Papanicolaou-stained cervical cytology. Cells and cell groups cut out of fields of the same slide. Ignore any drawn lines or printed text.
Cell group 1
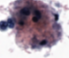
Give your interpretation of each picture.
Shift in flora suggestive of bacterial vaginosis.
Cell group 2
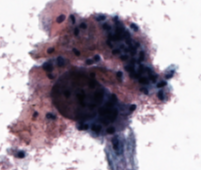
This shows shift in flora suggestive of bacterial vaginosis.
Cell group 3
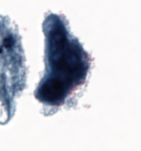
Interpretation: HSV-infected cell(s).
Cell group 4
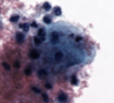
The finding here is shift in flora suggestive of bacterial vaginosis.
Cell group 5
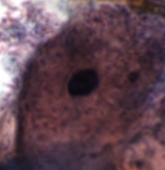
Seen here: superficial squamous cell(s) (category: normal cellular component).
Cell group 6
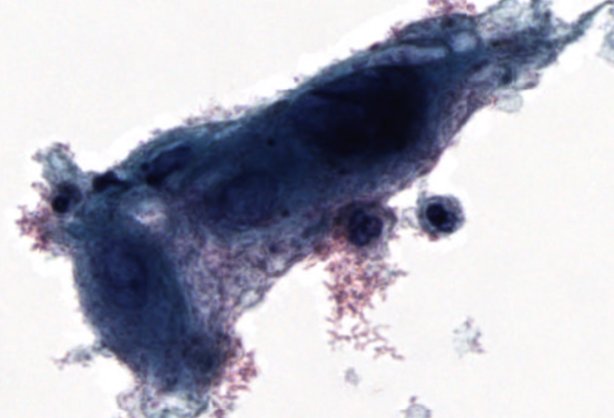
Read as HSV-infected cell(s).